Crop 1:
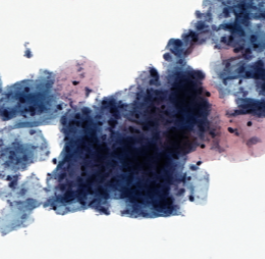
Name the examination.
Papanicolaou-stained cervical cytology.
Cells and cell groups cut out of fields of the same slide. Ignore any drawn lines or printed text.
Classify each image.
Read as Gardnerella vaginalis (shift in flora suggestive of bacterial vaginosis).
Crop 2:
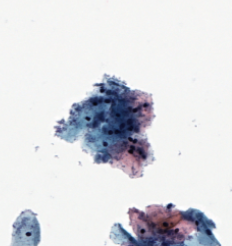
Interpretation: Gardnerella vaginalis (shift in flora suggestive of bacterial vaginosis).
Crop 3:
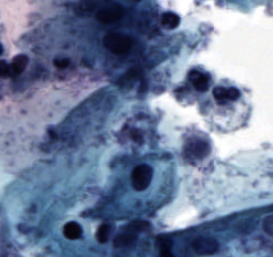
Read as Gardnerella vaginalis (shift in flora suggestive of bacterial vaginosis).
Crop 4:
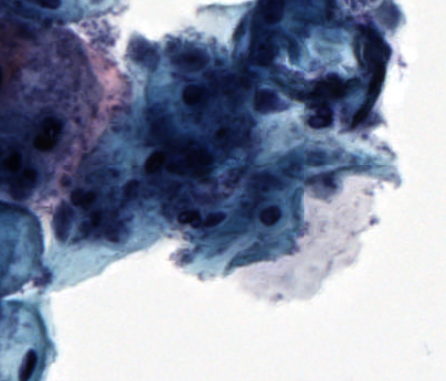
Seen here: Gardnerella vaginalis (shift in flora suggestive of bacterial vaginosis) (category: organism).
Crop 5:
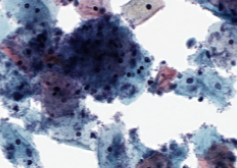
Read as Gardnerella vaginalis (shift in flora suggestive of bacterial vaginosis).